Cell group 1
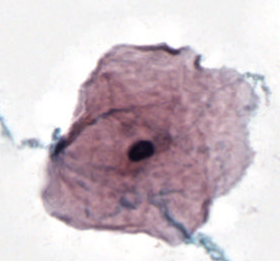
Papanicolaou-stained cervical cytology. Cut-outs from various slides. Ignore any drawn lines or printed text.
Interpretation: superficial squamous cell(s).
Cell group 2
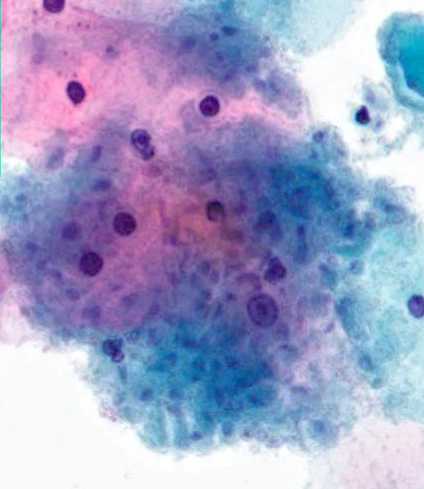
Interpretation: Trichomonas vaginalis.
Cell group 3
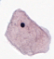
This shows superficial squamous cell(s).
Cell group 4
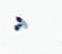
Polymorphonuclear neutrophil(s).
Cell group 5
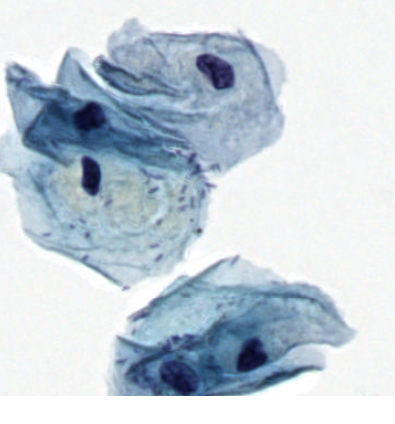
Seen here: intermediate squamous cell(s) (category: normal cellular component).